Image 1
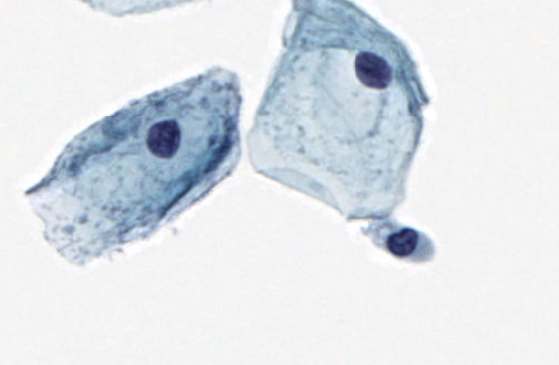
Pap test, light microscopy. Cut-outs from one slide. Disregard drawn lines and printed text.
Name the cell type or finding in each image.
Read as intermediate squamous cell(s).
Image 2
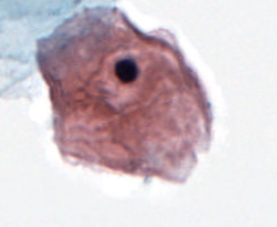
Seen here: superficial squamous cell(s) (category: normal cellular component).
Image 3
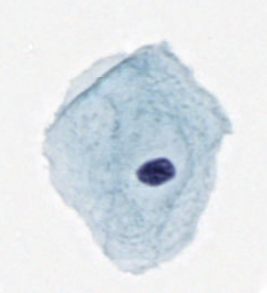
Read as intermediate squamous cell(s).
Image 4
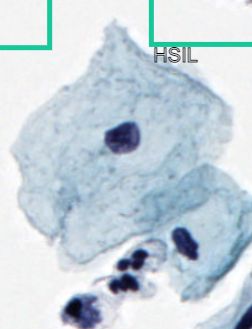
Intermediate squamous cell(s).